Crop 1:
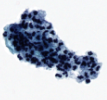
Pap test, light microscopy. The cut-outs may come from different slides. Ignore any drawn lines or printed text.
Interpretation: neutrophil(s).
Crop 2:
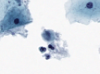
Read as Trichomonas vaginalis.
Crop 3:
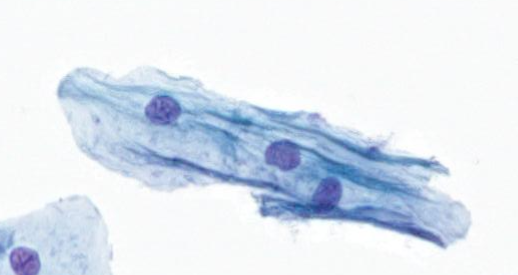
Read as intermediate squamous cell(s).
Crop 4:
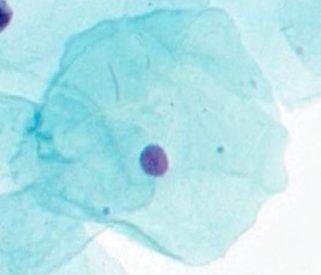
Read as intermediate squamous cell(s).
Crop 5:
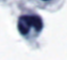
Interpretation: neutrophil(s).
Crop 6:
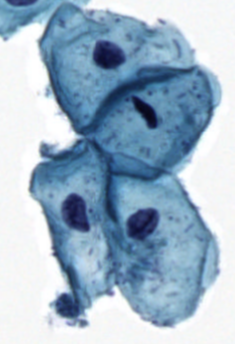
Seen here: pregnancy-associated change (category: non-neoplastic finding).
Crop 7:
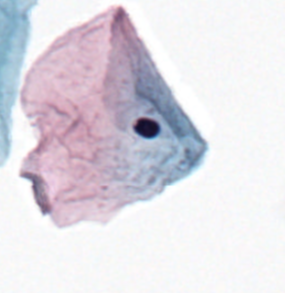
Seen here: superficial squamous cell(s) (category: normal cellular component).
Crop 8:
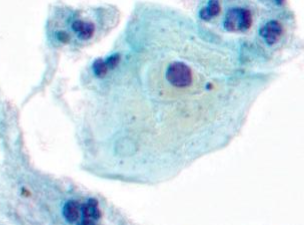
This shows intermediate squamous cell(s).